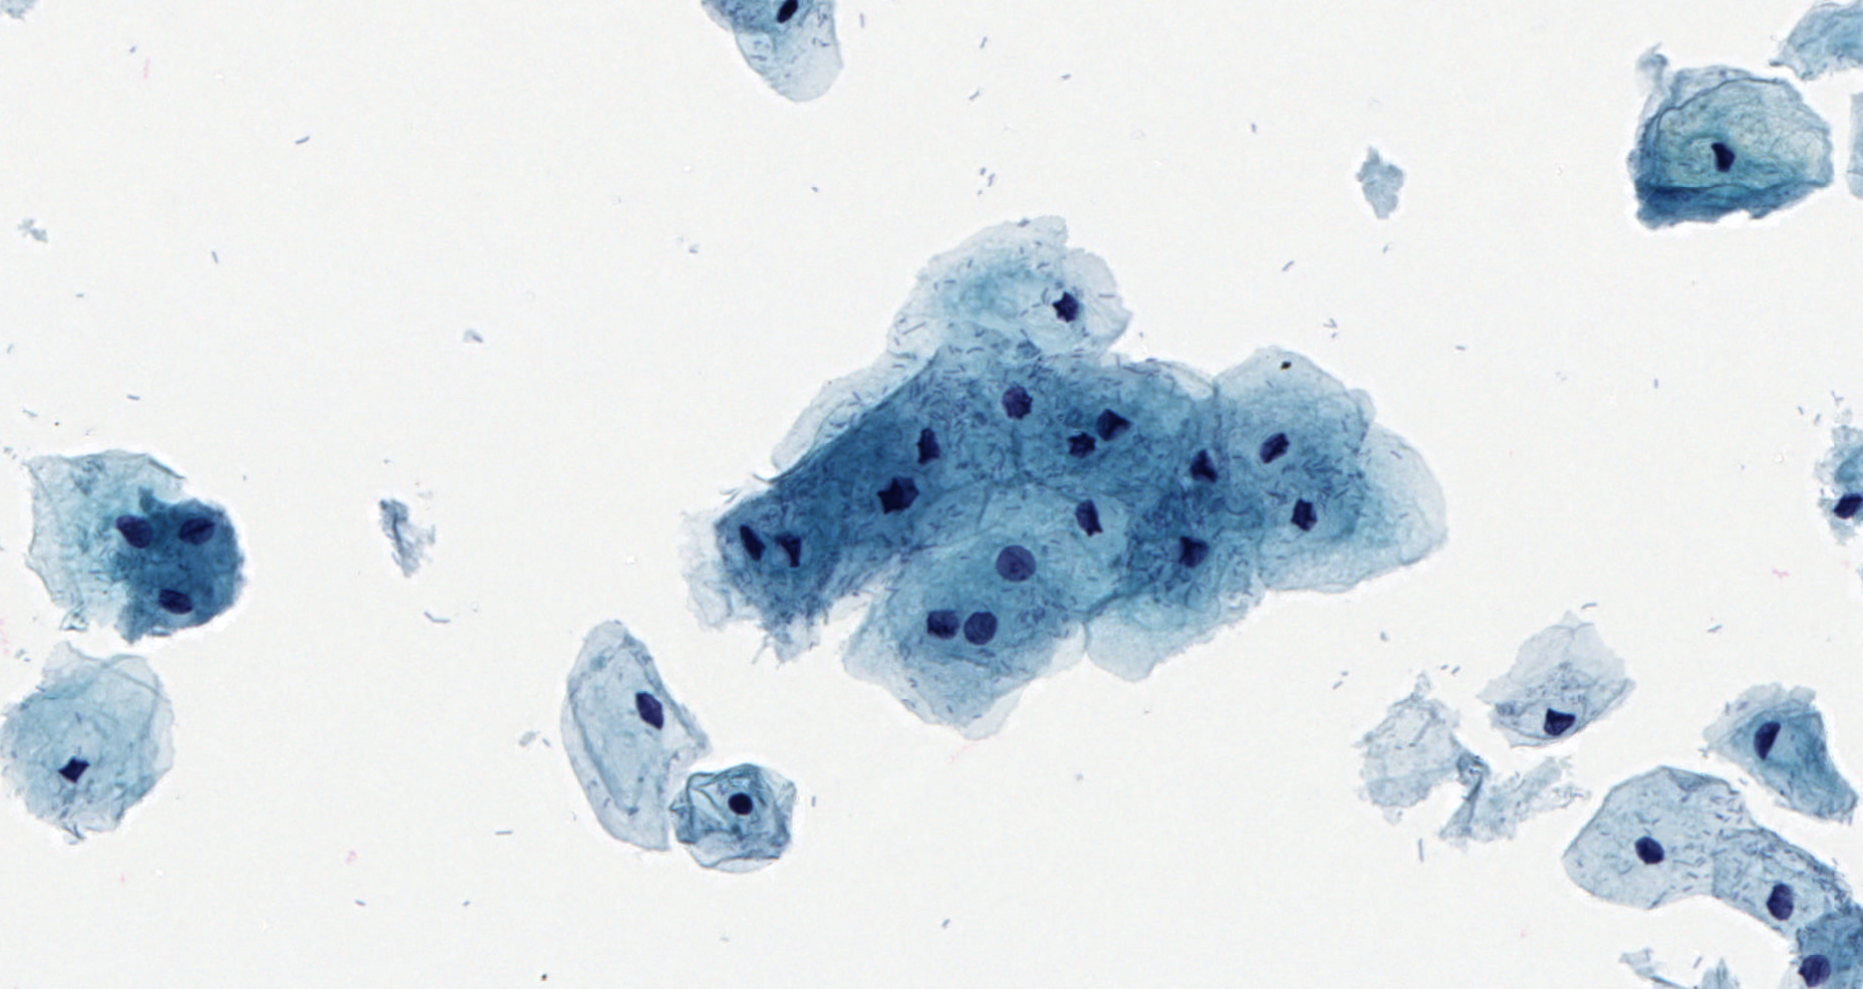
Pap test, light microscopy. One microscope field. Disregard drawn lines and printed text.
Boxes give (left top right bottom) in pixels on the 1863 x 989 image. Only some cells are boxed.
Intermediate squamous cell(s) at (695 157 1494 775)